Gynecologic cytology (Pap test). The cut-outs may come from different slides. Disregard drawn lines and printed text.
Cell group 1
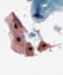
Superficial squamous cell(s).
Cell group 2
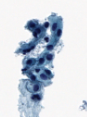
Read as parabasal cell(s).
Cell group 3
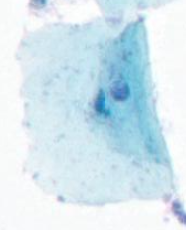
Seen here: superficial squamous cell(s) (category: normal cellular component).
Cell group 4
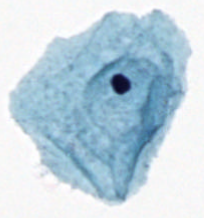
Superficial squamous cell(s).